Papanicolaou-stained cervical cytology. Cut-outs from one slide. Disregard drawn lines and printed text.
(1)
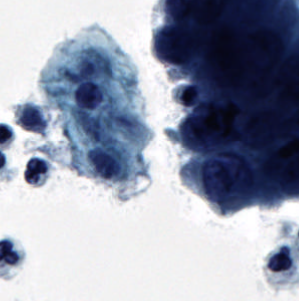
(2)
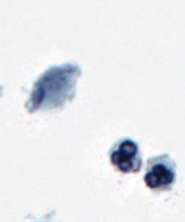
Image 1: Trichomonas vaginalis
Image 2: Trichomonas vaginalis